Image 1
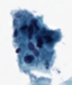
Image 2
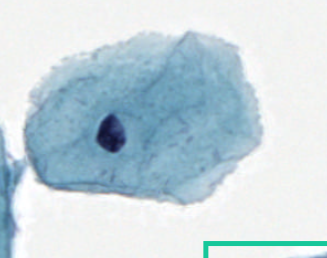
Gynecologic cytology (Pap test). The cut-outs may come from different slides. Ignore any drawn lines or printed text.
Image 1: squamous metaplasia
Image 2: intermediate squamous cell(s)